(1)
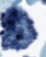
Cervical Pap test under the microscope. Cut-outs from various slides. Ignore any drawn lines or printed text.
The finding here is shift in flora suggestive of bacterial vaginosis.
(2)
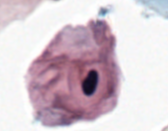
Seen here: superficial squamous cell(s) (category: normal cellular component).
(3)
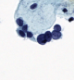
This shows high-grade squamous intraepithelial lesion (HSIL).
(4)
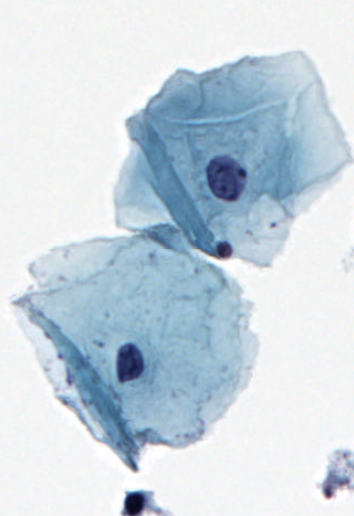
Read as intermediate squamous cell(s).